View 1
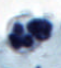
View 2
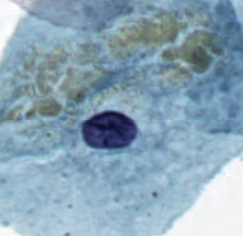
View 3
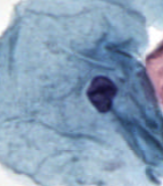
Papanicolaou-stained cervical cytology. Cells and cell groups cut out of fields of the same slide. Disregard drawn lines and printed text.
View 1: neutrophil(s)
View 2: intermediate squamous cell(s)
View 3: intermediate squamous cell(s)